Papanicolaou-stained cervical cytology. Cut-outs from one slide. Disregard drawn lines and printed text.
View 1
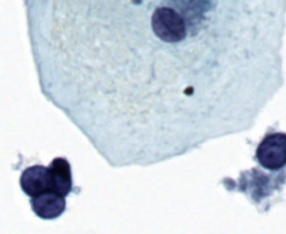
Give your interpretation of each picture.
This shows intermediate squamous cell(s).
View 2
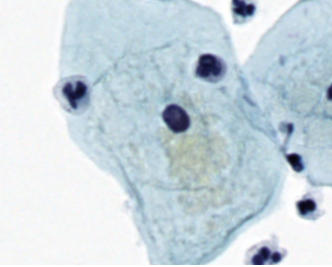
Read as superficial squamous cell(s).
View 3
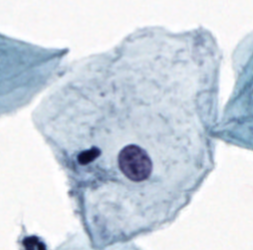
Intermediate squamous cell(s). Category: normal cellular component.
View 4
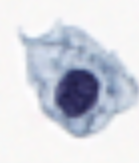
This shows parabasal cell(s).